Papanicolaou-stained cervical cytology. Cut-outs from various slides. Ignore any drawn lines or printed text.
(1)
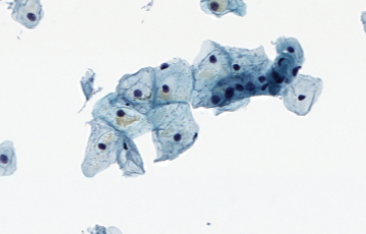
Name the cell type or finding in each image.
Read as intermediate squamous cell(s).
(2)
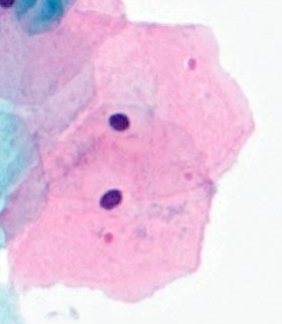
Read as superficial squamous cell(s).
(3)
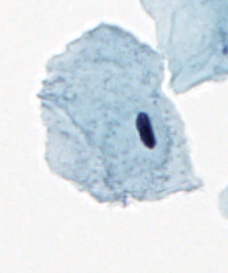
Interpretation: superficial squamous cell(s).
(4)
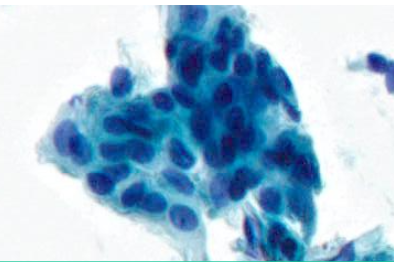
Seen here: squamous metaplasia (category: non-neoplastic finding).
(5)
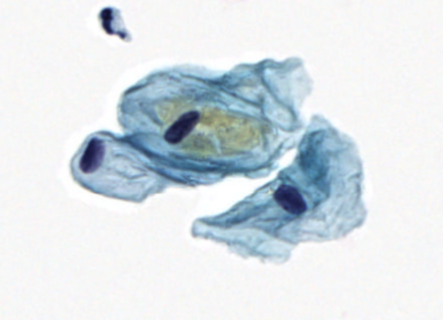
Seen here: intermediate squamous cell(s) (category: normal cellular component).